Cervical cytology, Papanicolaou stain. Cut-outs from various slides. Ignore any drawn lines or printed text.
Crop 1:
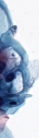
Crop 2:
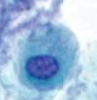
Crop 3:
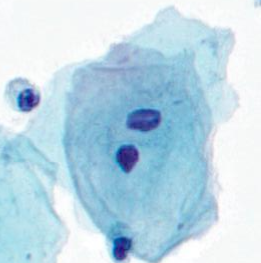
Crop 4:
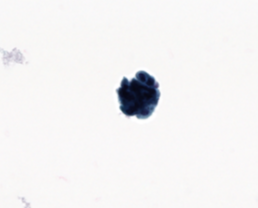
Crop 1: LSIL
Crop 2: squamous metaplasia
Crop 3: intermediate squamous cell(s)
Crop 4: parabasal cell(s)